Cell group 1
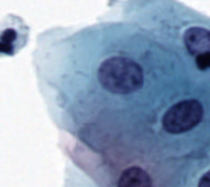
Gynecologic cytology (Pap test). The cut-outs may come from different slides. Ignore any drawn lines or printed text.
Seen here: intermediate squamous cell(s) (category: normal cellular component).
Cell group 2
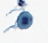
Read as parabasal cell(s).